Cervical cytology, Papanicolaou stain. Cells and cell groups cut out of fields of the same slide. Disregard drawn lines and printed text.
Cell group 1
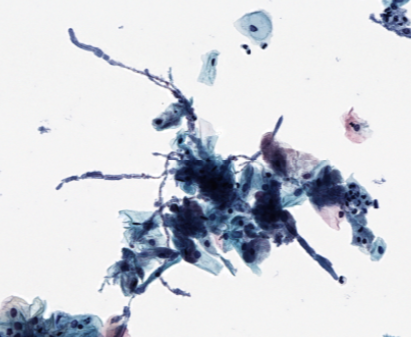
{"finding": "Candida spp.", "category": "organism"}
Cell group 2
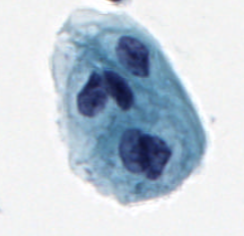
{"finding": "intermediate squamous cell(s)", "category": "normal cellular component"}
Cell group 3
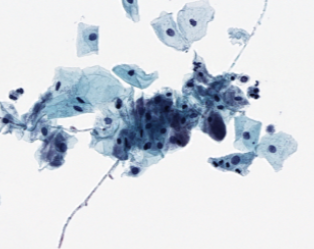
{"finding": "Candida spp.", "category": "organism"}
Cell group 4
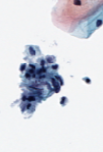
{"finding": "neutrophil(s)"}
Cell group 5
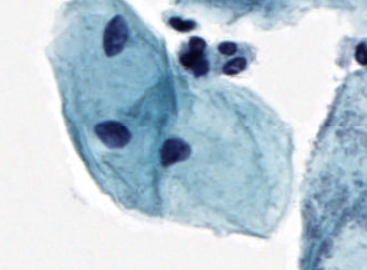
{"finding": "intermediate squamous cell(s)", "category": "normal cellular component"}